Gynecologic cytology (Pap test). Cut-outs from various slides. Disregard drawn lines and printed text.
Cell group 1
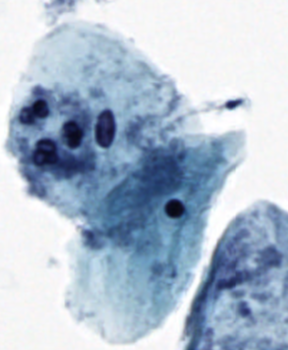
{"finding": "intermediate squamous cell(s)", "category": "normal cellular component"}
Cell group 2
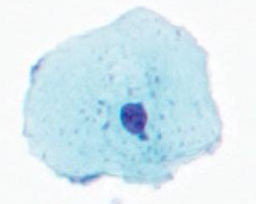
{"finding": "intermediate squamous cell(s)", "category": "normal cellular component"}
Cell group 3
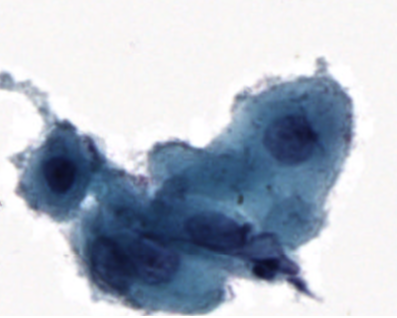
{"finding": "squamous metaplasia", "category": "non-neoplastic finding"}
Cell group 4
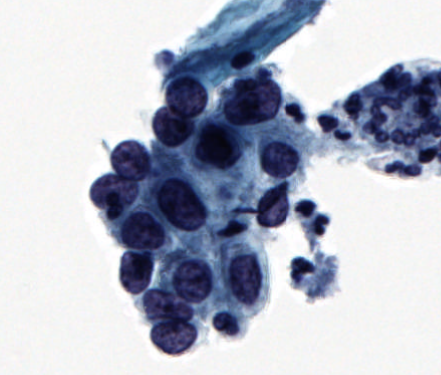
{"finding": "HSIL", "category": "epithelial cell abnormality, squamous"}
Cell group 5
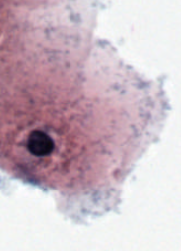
{"finding": "Gardnerella vaginalis", "category": "organism"}
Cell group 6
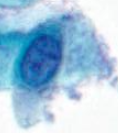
{"finding": "ASC-H", "category": "epithelial cell abnormality, squamous"}